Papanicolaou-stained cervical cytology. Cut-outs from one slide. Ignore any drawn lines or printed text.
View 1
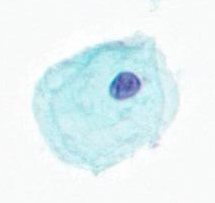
{"finding": "intermediate squamous cell(s)", "category": "normal cellular component"}
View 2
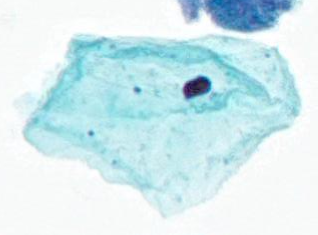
{"finding": "superficial squamous cell(s)", "category": "normal cellular component"}